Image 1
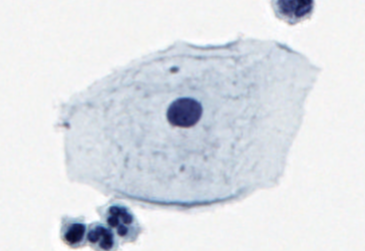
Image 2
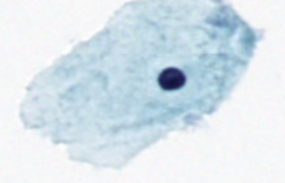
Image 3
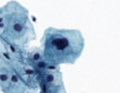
Gynecologic cytology (Pap test).
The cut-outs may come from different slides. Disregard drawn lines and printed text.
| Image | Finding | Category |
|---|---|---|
| 1 | superficial squamous cell(s) | normal cellular component |
| 2 | superficial squamous cell(s) | normal cellular component |
| 3 | ASC-US | epithelial cell abnormality, squamous |